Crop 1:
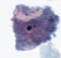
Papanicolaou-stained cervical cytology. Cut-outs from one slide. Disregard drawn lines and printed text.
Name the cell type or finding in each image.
Shift in flora suggestive of bacterial vaginosis.
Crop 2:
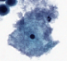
The finding here is shift in flora suggestive of bacterial vaginosis.
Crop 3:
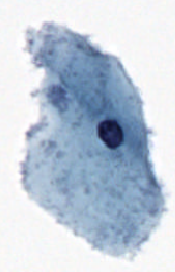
This shows intermediate squamous cell(s).